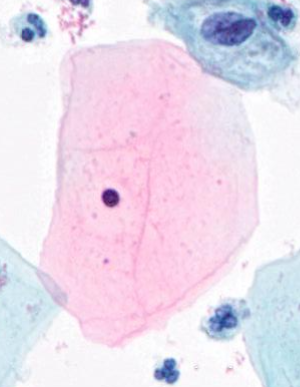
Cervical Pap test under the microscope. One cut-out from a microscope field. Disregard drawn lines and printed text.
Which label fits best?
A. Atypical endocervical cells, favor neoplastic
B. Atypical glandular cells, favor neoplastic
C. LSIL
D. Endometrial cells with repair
C. LSIL